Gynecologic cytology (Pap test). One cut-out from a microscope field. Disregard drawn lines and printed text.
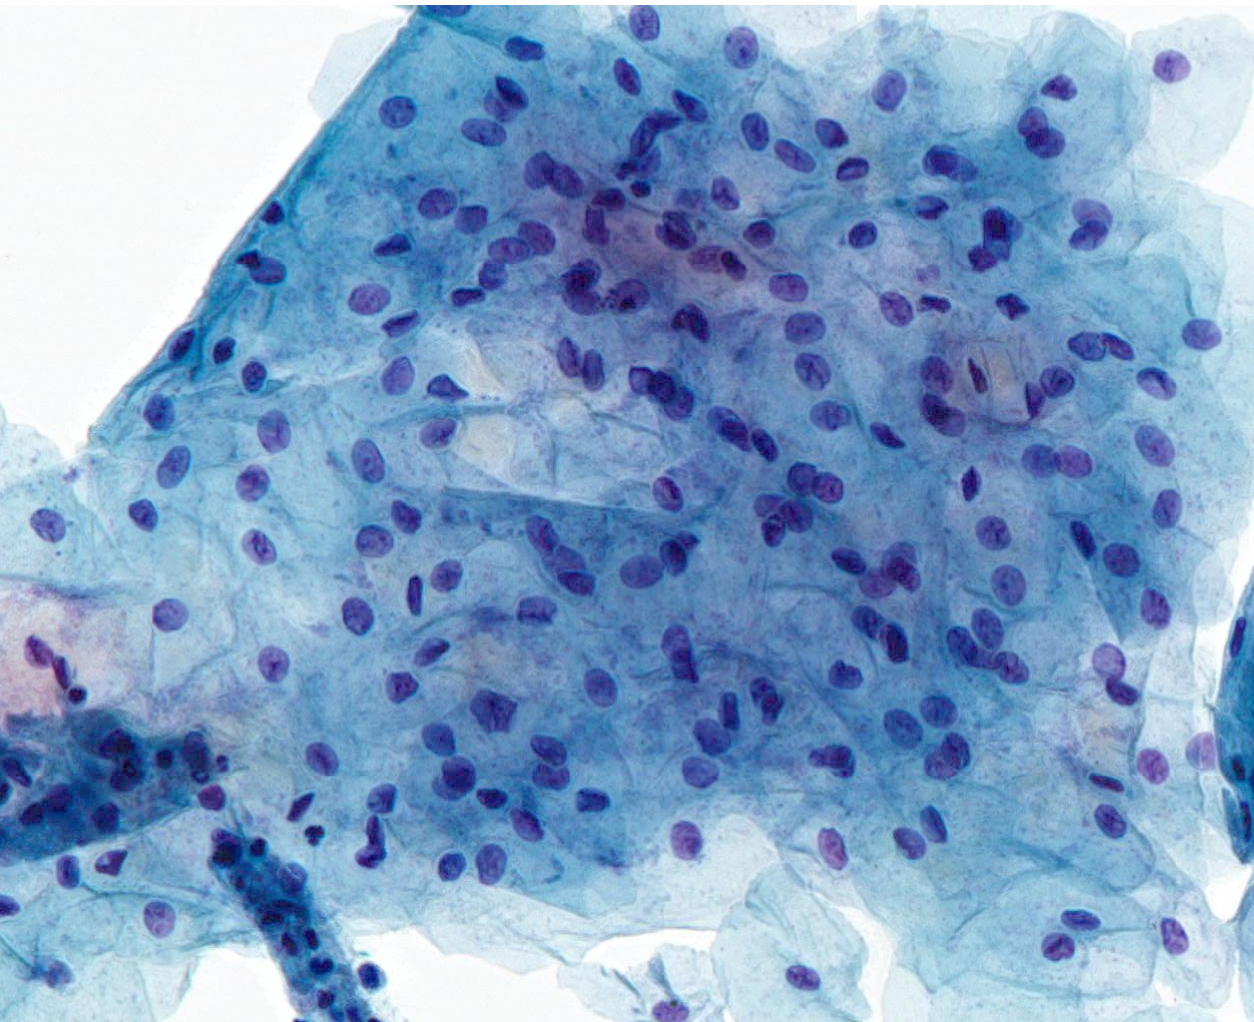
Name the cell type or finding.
This shows intermediate squamous cell(s).